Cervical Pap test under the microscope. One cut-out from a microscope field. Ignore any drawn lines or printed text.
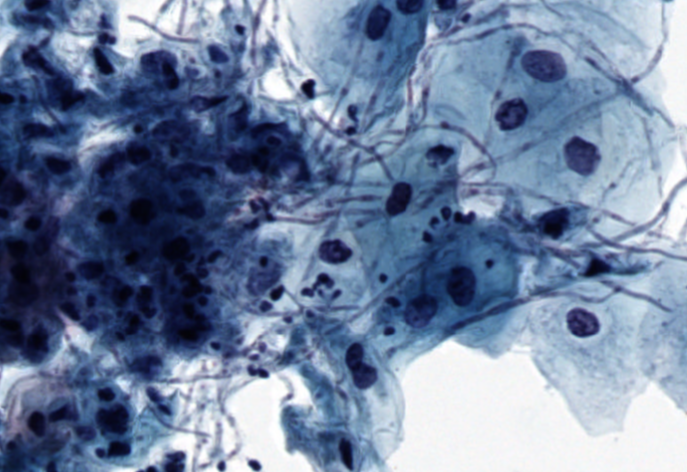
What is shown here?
The finding here is Candida spp.